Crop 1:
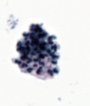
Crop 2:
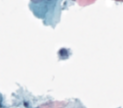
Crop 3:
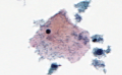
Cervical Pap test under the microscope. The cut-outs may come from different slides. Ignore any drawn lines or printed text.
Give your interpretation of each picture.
Crop 1: polymorphonuclear neutrophil(s)
Crop 2: Trichomonas vaginalis
Crop 3: superficial squamous cell(s)